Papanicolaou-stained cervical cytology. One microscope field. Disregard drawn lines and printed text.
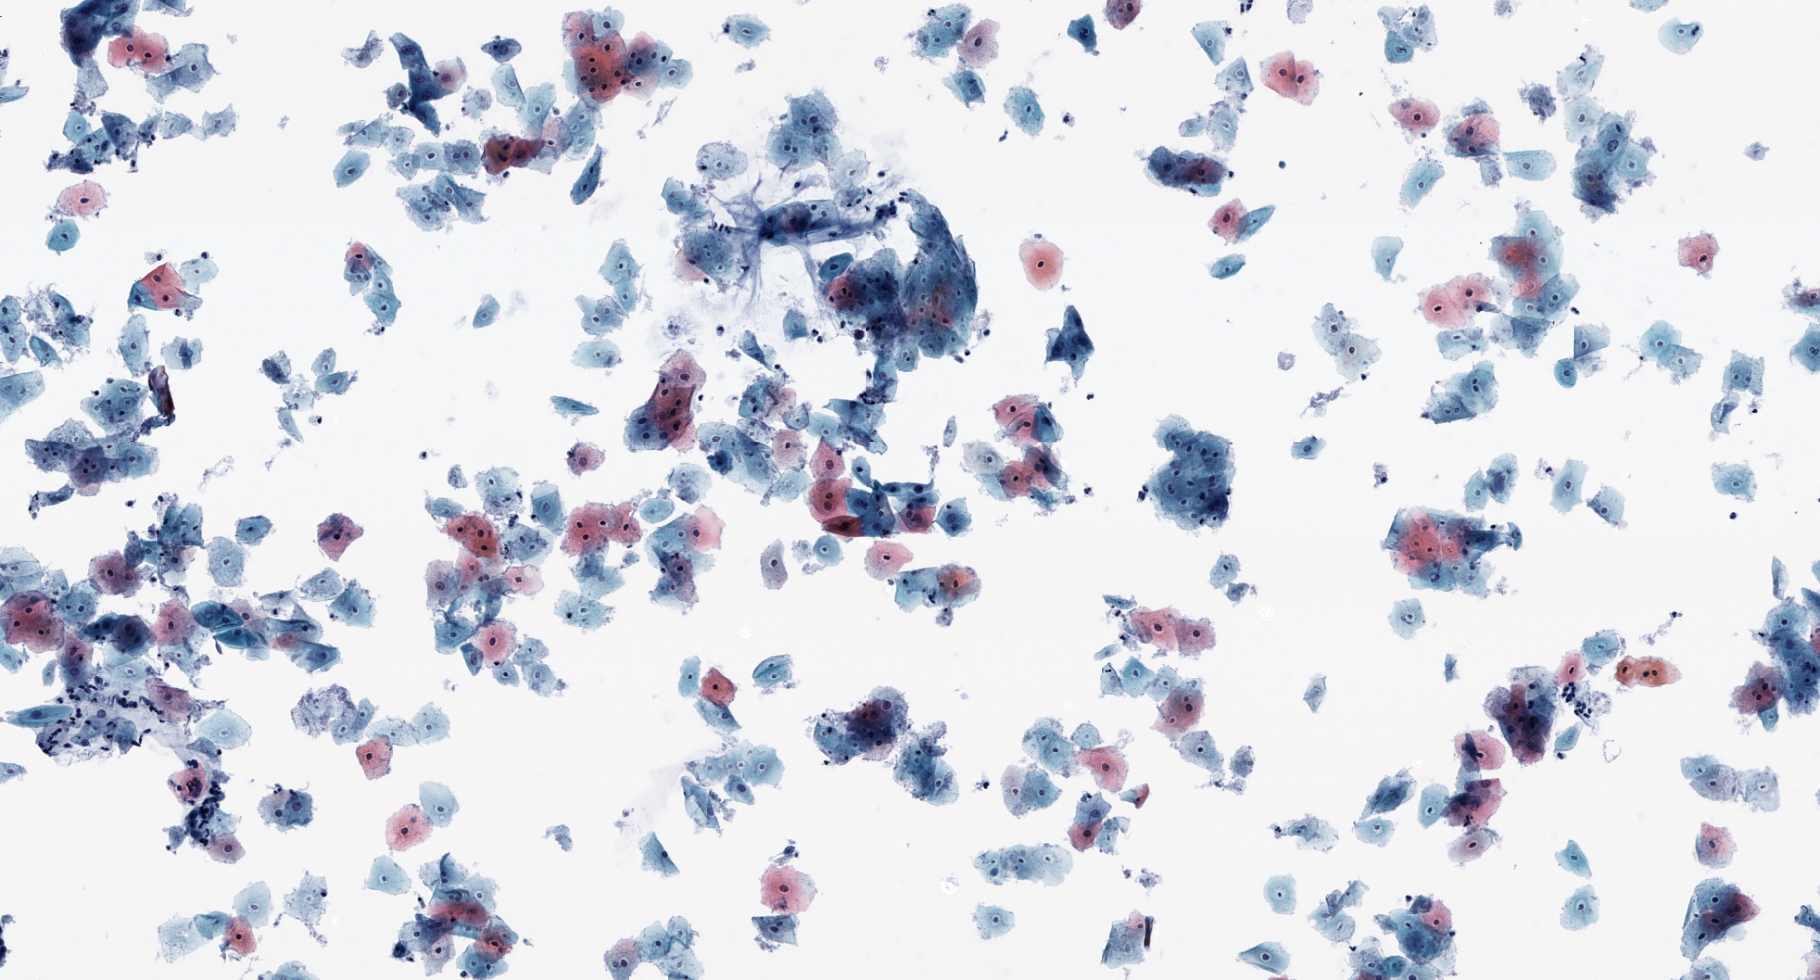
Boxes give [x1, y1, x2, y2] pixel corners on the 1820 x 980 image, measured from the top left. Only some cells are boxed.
- [726, 731, 801, 797]: squamous cell(s) with a perinuclear halo
- [942, 874, 1046, 963]: squamous cell(s) with a perinuclear halo
- [1532, 864, 1639, 956]: squamous cell(s) with a perinuclear halo